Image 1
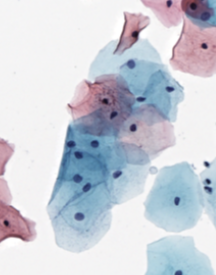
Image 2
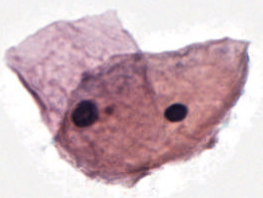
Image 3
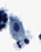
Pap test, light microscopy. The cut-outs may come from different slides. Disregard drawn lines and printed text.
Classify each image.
Image 1: intermediate squamous cell(s)
Image 2: superficial squamous cell(s)
Image 3: intermediate squamous cell(s)